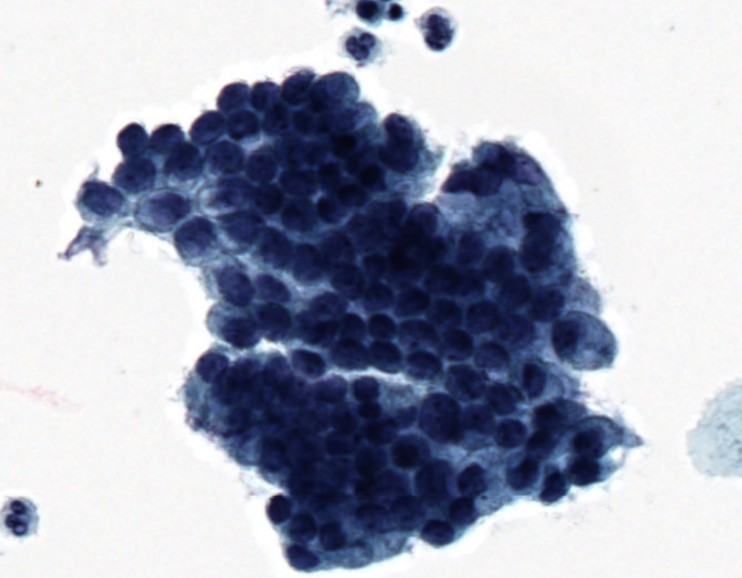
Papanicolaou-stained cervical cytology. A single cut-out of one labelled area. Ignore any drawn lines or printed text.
Finding: endocervical cell(s)
Category: normal cellular component